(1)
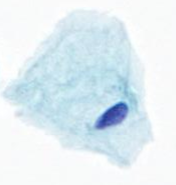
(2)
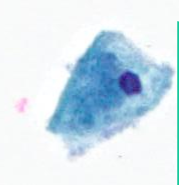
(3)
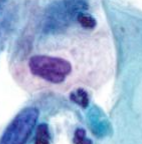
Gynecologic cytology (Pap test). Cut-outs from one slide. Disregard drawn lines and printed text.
{"image_1": "intermediate squamous cell(s)", "image_2": "Gardnerella vaginalis", "image_3": "ASC-H"}